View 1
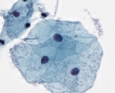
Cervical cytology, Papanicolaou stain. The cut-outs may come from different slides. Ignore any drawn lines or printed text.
Read as intermediate squamous cell(s).
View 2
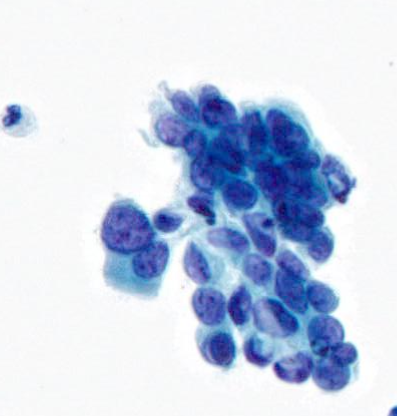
Atypical endocervical cells, favor neoplastic.
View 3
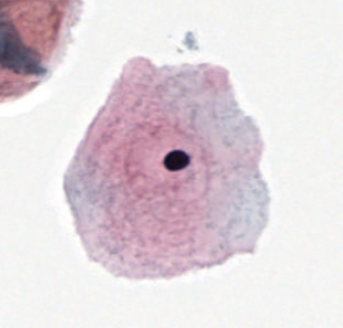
Seen here: superficial squamous cell(s) (category: normal cellular component).
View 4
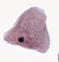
Read as superficial squamous cell(s).
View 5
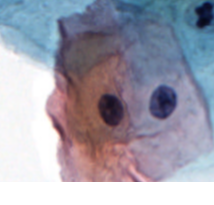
Intermediate squamous cell(s).
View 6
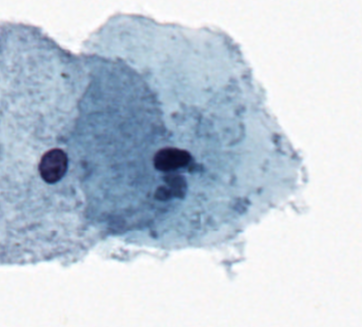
The finding here is Gardnerella vaginalis (shift in flora suggestive of bacterial vaginosis).
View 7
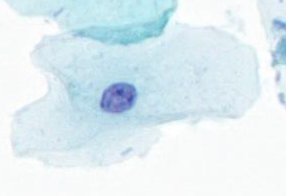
Intermediate squamous cell(s).
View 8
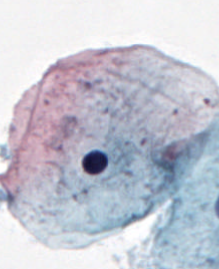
Read as superficial squamous cell(s).